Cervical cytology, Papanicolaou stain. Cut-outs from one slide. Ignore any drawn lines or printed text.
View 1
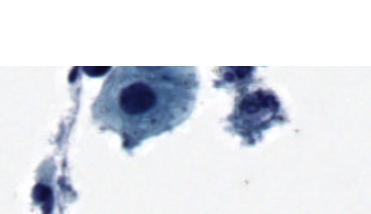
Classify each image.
Interpretation: squamous metaplasia.
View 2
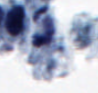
Interpretation: polymorphonuclear neutrophil(s).
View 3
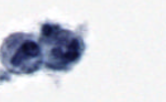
This shows polymorphonuclear neutrophil(s).
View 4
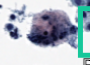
Seen here: Gardnerella vaginalis (shift in flora suggestive of bacterial vaginosis) (category: organism).
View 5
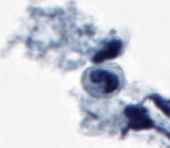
This shows polymorphonuclear neutrophil(s).
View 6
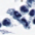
The finding here is polymorphonuclear neutrophil(s).
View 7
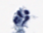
Interpretation: polymorphonuclear neutrophil(s).
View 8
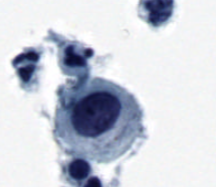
Squamous metaplasia. Category: non-neoplastic finding.